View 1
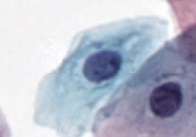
Gynecologic cytology (Pap test).
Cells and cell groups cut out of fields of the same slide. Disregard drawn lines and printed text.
Finding: intermediate squamous cell(s)
Category: normal cellular component
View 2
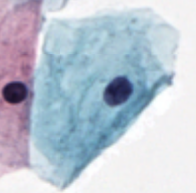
Finding: intermediate squamous cell(s)
Category: normal cellular component
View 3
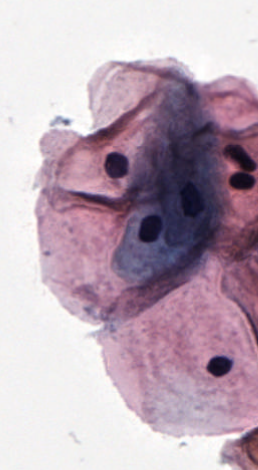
Finding: superficial squamous cell(s)
Category: normal cellular component
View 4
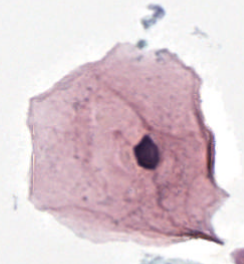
Finding: superficial squamous cell(s)
Category: normal cellular component
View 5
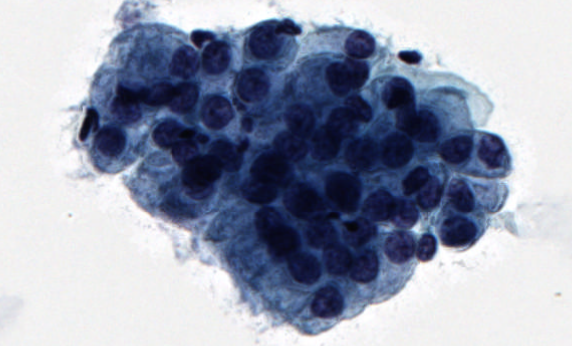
Finding: endocervical glandular cell(s)
Category: normal cellular component
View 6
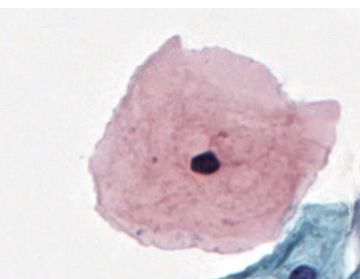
Finding: superficial squamous cell(s)
Category: normal cellular component
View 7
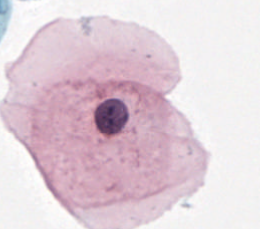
Finding: superficial squamous cell(s)
Category: normal cellular component
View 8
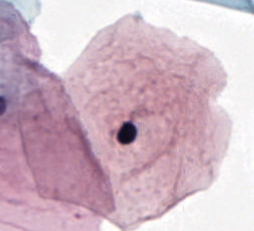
Finding: superficial squamous cell(s)
Category: normal cellular component